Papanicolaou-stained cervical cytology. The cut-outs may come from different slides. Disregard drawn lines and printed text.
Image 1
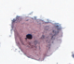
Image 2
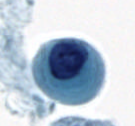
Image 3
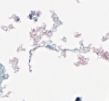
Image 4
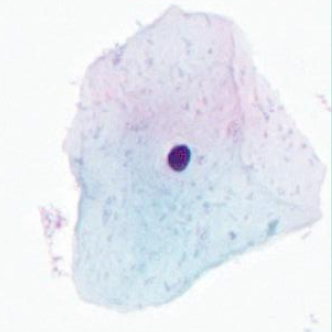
Image 1: superficial squamous cell(s)
Image 2: parabasal cell(s)
Image 3: fungal organisms morphologically consistent with Candida spp.
Image 4: superficial squamous cell(s)